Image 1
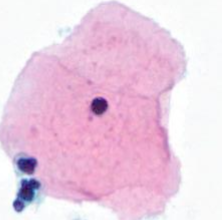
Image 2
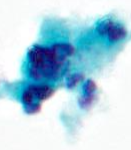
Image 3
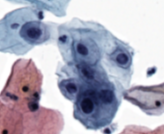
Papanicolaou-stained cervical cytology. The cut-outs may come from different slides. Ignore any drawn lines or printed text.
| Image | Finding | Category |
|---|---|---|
| 1 | superficial squamous cell(s) | normal cellular component |
| 2 | polymorphonuclear neutrophil(s) | - |
| 3 | LSIL | epithelial cell abnormality, squamous |